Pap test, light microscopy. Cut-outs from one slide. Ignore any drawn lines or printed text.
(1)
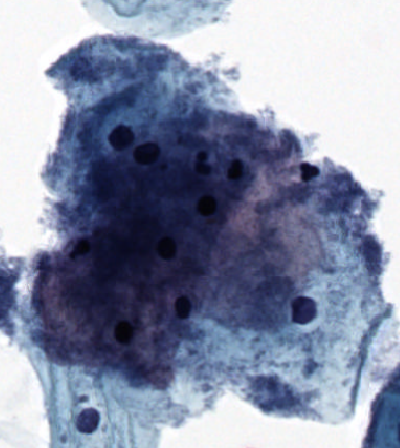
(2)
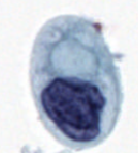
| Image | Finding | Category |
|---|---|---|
| 1 | Gardnerella vaginalis (shift in flora suggestive of bacterial vaginosis) | organism |
| 2 | ASC-H | epithelial cell abnormality, squamous |